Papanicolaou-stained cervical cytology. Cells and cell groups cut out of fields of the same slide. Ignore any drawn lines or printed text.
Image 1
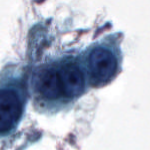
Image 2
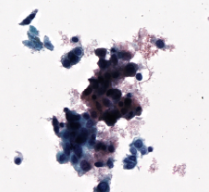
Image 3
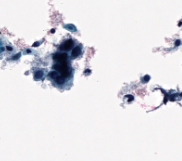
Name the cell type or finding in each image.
Image 1: atypical squamous cells, cannot exclude HSIL (ASC-H)
Image 2: atypical squamous cells, cannot exclude HSIL (ASC-H)
Image 3: atypical squamous cells, cannot exclude HSIL (ASC-H)